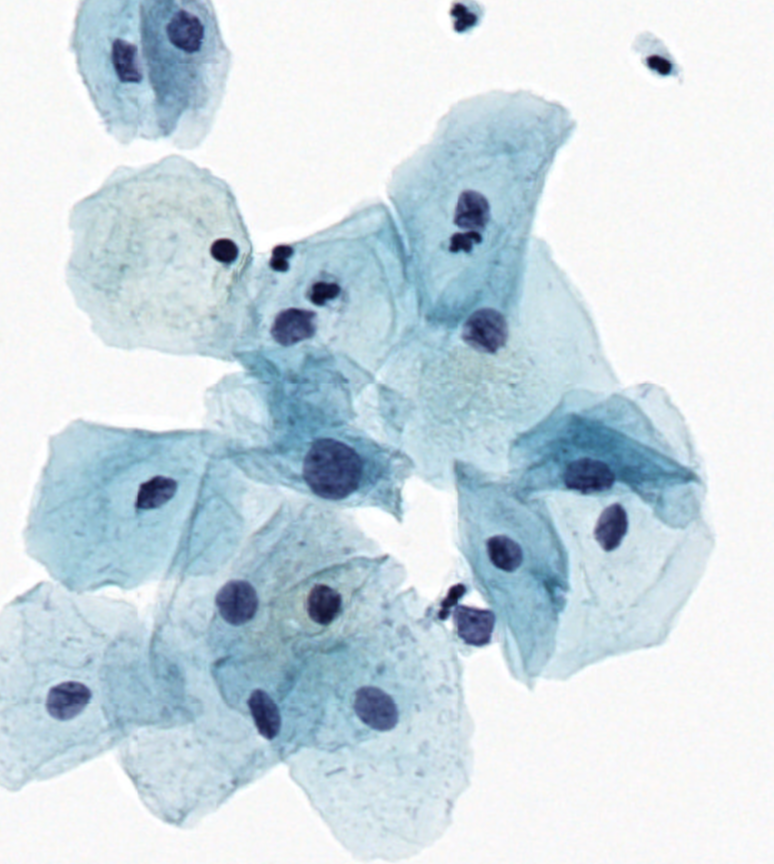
Gynecologic cytology (Pap test).
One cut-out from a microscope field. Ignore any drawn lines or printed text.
Finding: ASC-US
Category: epithelial cell abnormality, squamous